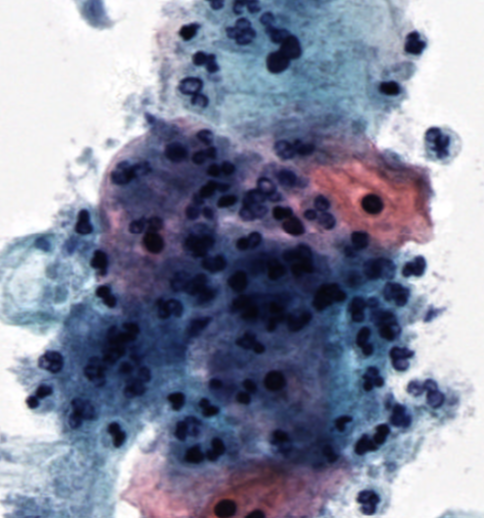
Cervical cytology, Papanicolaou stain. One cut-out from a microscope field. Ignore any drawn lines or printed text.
Polymorphonuclear neutrophil(s).